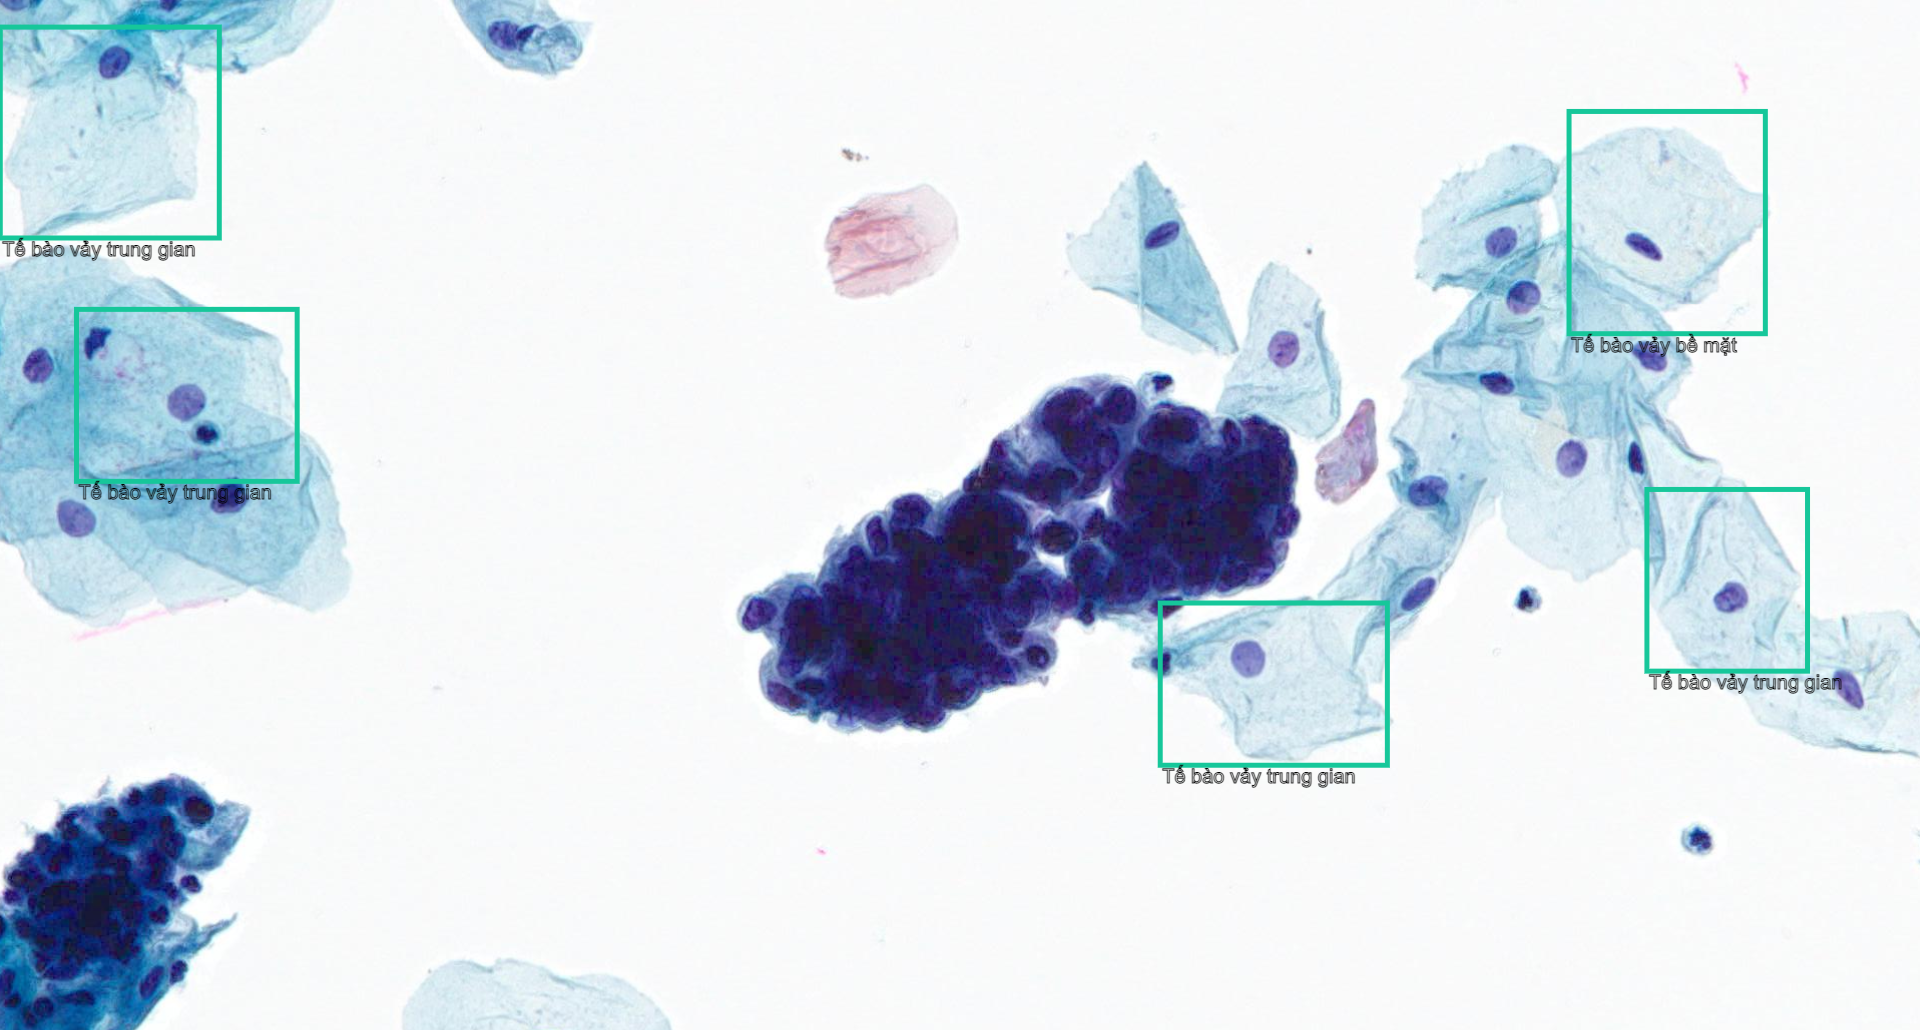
Cervical cytology, Papanicolaou stain.
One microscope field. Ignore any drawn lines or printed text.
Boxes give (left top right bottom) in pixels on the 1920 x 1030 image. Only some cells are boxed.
- (0 27 219 238): intermediate squamous cell(s)
- (77 309 297 481): intermediate squamous cell(s)
- (730 326 1311 734): HSIL
- (1160 603 1387 765): intermediate squamous cell(s)
- (1569 111 1765 334): superficial squamous cell(s)
- (1647 489 1808 671): intermediate squamous cell(s)